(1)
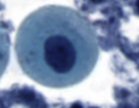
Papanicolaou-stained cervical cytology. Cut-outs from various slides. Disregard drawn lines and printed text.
Finding: parabasal cell(s)
Category: normal cellular component
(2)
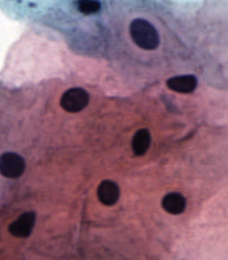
Finding: superficial squamous cell(s)
Category: normal cellular component
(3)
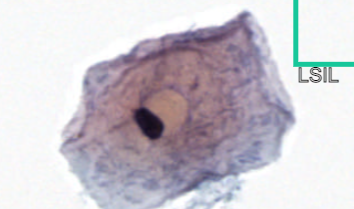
Finding: superficial squamous cell(s)
Category: normal cellular component
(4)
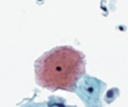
Finding: superficial squamous cell(s)
Category: normal cellular component